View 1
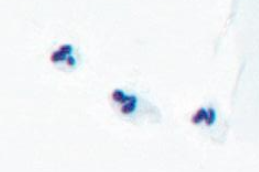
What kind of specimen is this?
Pap test, light microscopy.
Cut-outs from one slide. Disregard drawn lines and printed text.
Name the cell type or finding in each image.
The finding here is polymorphonuclear neutrophil(s).
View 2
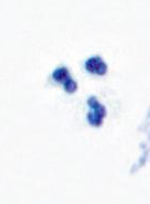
Read as polymorphonuclear neutrophil(s).
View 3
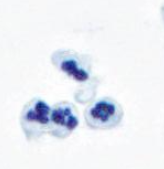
Polymorphonuclear neutrophil(s).
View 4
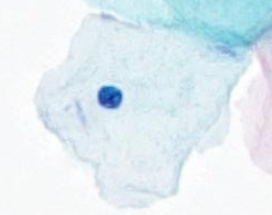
This shows superficial squamous cell(s).